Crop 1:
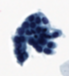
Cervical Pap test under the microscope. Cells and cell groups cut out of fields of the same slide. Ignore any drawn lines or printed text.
Read as endocervical glandular cell(s).
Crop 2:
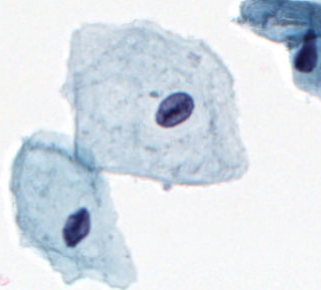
The finding here is intermediate squamous cell(s).
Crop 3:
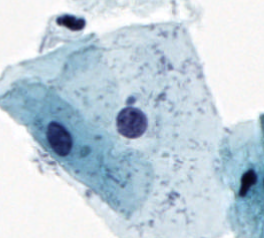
Intermediate squamous cell(s).
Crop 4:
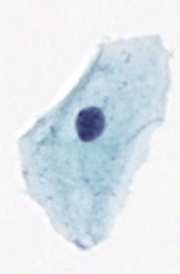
Seen here: intermediate squamous cell(s) (category: normal cellular component).
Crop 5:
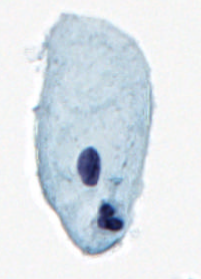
Seen here: intermediate squamous cell(s) (category: normal cellular component).